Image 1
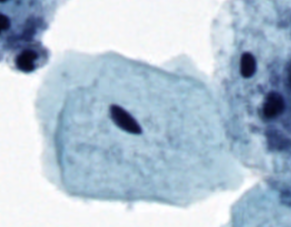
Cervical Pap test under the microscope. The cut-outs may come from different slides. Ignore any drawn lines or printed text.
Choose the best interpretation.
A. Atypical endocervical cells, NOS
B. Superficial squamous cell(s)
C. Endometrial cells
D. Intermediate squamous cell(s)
B. Superficial squamous cell(s)
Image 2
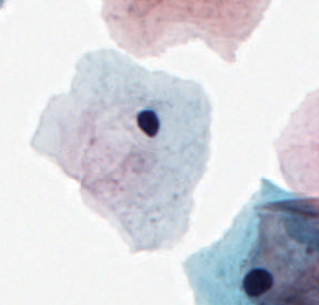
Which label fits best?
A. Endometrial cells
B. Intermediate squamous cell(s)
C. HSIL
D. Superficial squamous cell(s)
D. Superficial squamous cell(s)
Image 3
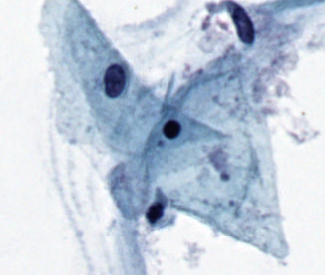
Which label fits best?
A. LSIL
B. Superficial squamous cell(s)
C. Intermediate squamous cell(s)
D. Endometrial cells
C. Intermediate squamous cell(s)